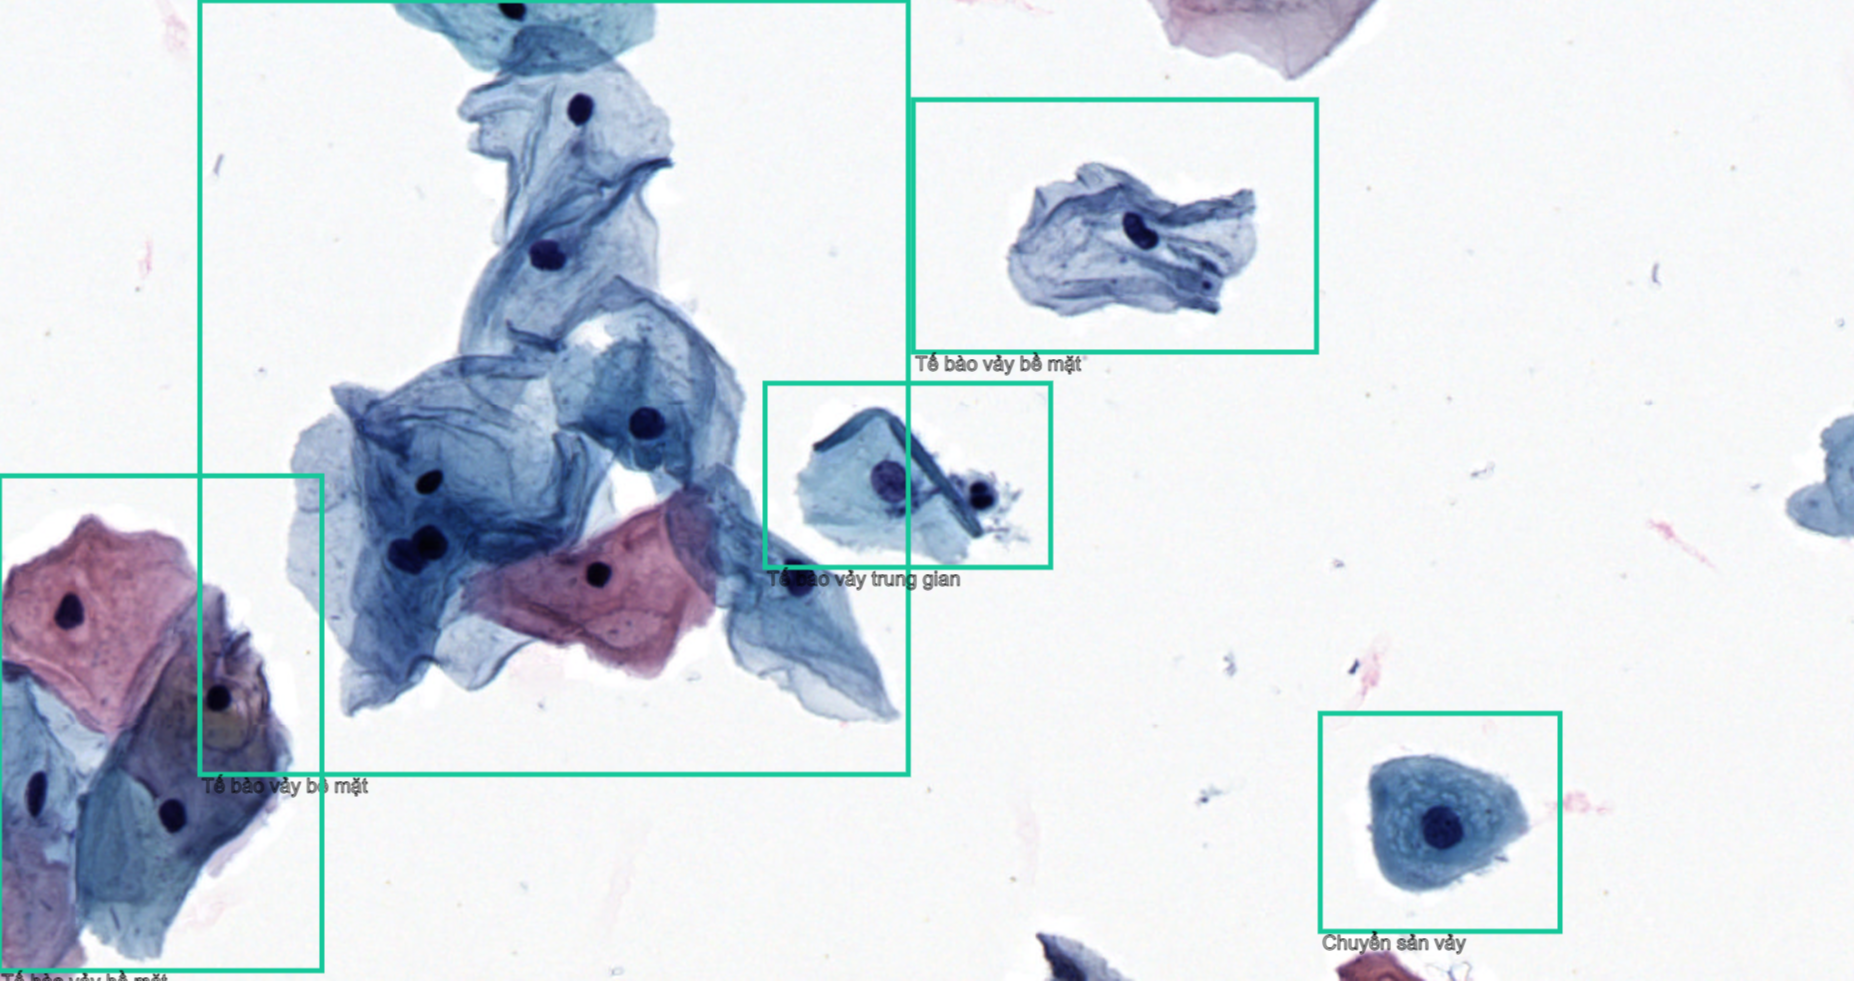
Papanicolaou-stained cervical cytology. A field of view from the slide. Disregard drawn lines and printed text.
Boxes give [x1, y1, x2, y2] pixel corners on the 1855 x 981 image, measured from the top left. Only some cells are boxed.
1. Superficial squamous cell(s): [0, 476, 322, 971]
2. Intermediate squamous cell(s): [766, 384, 1051, 568]
3. Superficial squamous cell(s): [914, 100, 1317, 353]
4. Parabasal cell(s): [1321, 714, 1561, 932]